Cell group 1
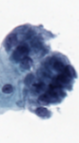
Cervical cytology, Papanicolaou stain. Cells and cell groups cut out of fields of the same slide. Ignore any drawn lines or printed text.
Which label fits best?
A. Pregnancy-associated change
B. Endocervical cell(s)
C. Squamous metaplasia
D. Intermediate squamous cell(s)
B. Endocervical cell(s)
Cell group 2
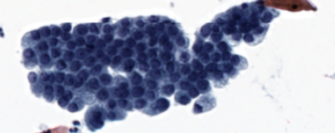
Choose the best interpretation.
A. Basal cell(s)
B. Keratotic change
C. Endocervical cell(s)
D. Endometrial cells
C. Endocervical cell(s)